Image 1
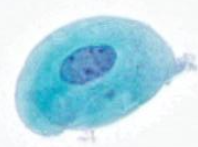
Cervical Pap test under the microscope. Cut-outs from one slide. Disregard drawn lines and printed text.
The finding here is squamous metaplasia.
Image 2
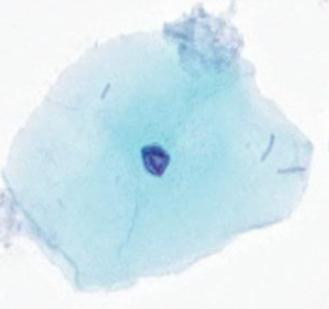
Superficial squamous cell(s). Category: normal cellular component.
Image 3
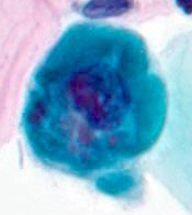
Interpretation: cell(s) infected with herpes simplex virus (HSV).